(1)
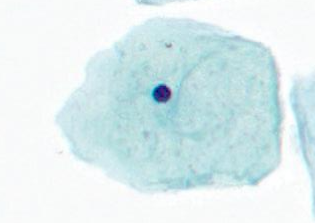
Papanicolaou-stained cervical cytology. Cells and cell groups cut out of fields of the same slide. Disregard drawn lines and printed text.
{"finding": "superficial squamous cell(s)", "category": "normal cellular component"}
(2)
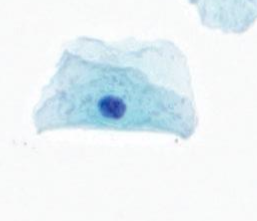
{"finding": "intermediate squamous cell(s)", "category": "normal cellular component"}
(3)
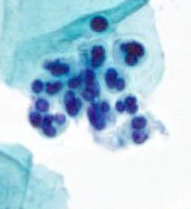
{"finding": "neutrophil(s)"}
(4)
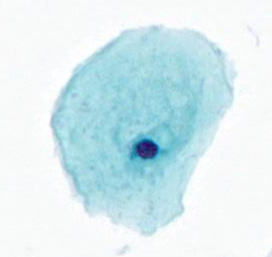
{"finding": "superficial squamous cell(s)", "category": "normal cellular component"}